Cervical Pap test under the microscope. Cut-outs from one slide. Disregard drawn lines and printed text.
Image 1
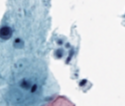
{"finding": "Trichomonas vaginalis", "category": "organism"}
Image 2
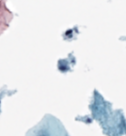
{"finding": "Trichomonas vaginalis", "category": "organism"}
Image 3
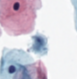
{"finding": "Trichomonas vaginalis", "category": "organism"}
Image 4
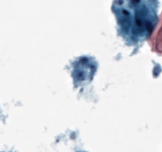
{"finding": "Trichomonas vaginalis", "category": "organism"}